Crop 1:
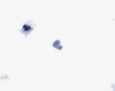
Papanicolaou-stained cervical cytology.
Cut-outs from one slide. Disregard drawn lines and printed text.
Finding: Trichomonas vaginalis
Category: organism
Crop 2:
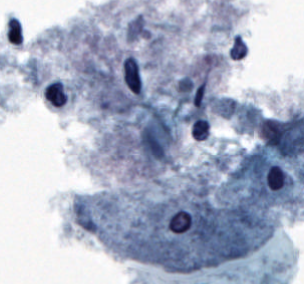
Finding: Trichomonas vaginalis
Category: organism
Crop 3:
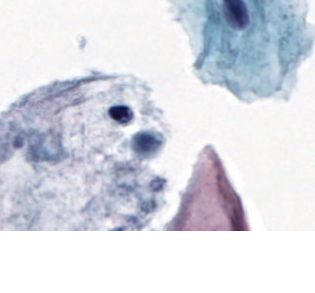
Finding: Trichomonas vaginalis
Category: organism
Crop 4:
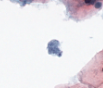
Finding: Trichomonas vaginalis
Category: organism
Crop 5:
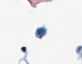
Finding: Trichomonas vaginalis
Category: organism